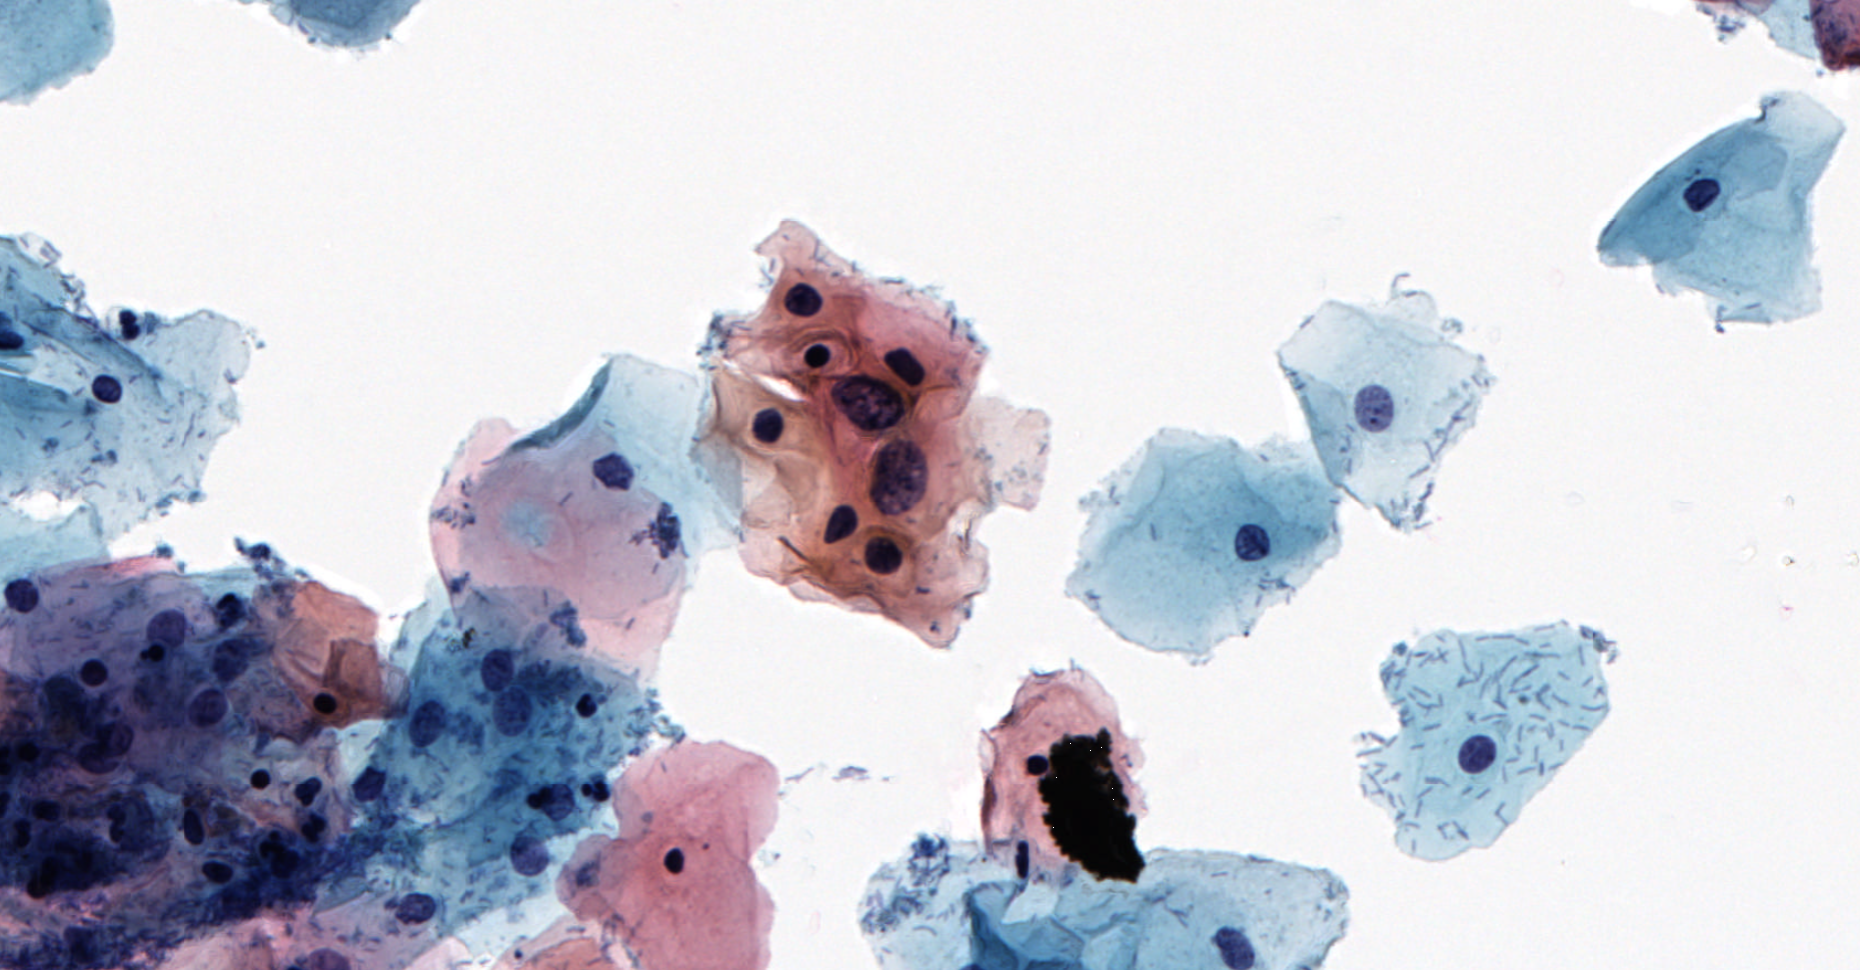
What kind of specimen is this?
Cervical cytology, Papanicolaou stain.
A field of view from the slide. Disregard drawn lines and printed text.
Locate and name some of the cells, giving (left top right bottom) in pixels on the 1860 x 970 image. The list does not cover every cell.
Low-grade squamous intraepithelial lesion (LSIL) at (634 152 1080 692)